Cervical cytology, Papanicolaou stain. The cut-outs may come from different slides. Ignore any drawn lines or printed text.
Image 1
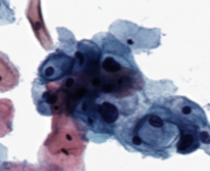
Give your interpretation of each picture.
Interpretation: LSIL.
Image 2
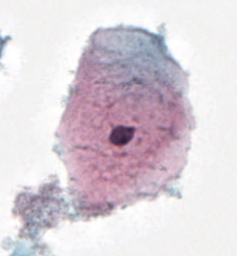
The finding here is superficial squamous cell(s).
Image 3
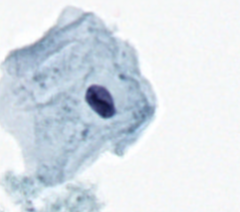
Read as intermediate squamous cell(s).
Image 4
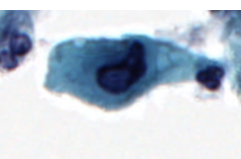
The finding here is ASC-H.
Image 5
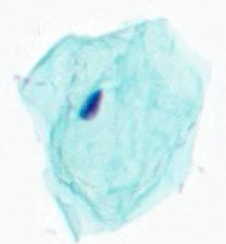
Read as superficial squamous cell(s).